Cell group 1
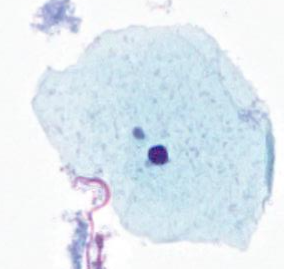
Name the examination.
Pap test, light microscopy.
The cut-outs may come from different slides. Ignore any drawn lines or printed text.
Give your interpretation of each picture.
Seen here: superficial squamous cell(s) (category: normal cellular component).
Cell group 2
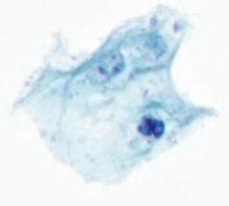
Superficial squamous cell(s).
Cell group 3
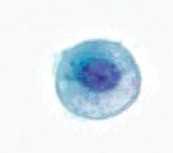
Interpretation: parabasal cell(s).
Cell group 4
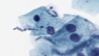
This shows fungal organisms morphologically consistent with Candida spp.
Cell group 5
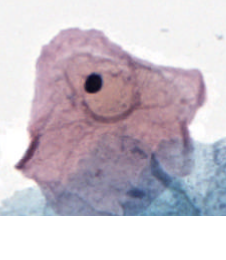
Interpretation: superficial squamous cell(s).